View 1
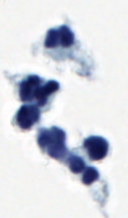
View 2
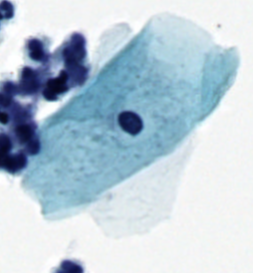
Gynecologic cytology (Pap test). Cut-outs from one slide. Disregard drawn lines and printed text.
View 1: neutrophil(s)
View 2: superficial squamous cell(s)